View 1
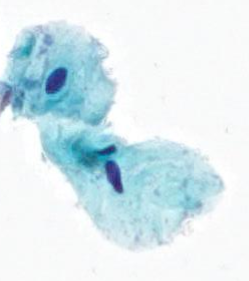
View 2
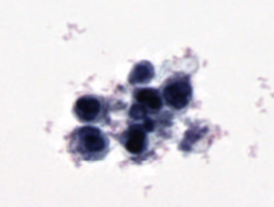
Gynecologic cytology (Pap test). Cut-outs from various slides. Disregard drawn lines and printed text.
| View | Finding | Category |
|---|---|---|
| 1 | superficial squamous cell(s) | normal cellular component |
| 2 | histiocyte(s) | - |